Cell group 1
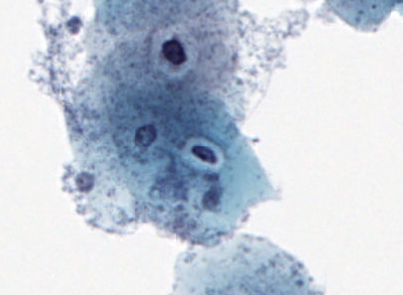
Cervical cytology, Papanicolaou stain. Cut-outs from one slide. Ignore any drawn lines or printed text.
This shows squamous cell(s) with a perinuclear halo.
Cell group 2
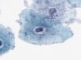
This shows squamous cell(s) with a perinuclear halo.
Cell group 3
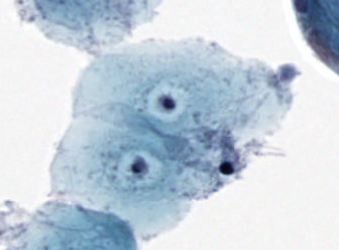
Read as squamous cell(s) with a perinuclear halo.
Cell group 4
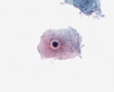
Read as squamous cell(s) with a perinuclear halo.
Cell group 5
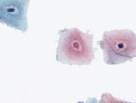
Read as squamous cell(s) with a perinuclear halo.